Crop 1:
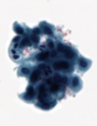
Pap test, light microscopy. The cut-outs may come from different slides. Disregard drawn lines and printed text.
Finding: parabasal cell(s)
Category: normal cellular component
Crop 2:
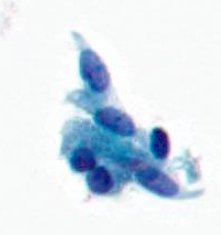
Finding: endocervical cell(s)
Category: normal cellular component
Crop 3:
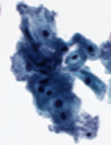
Finding: Gardnerella vaginalis (shift in flora suggestive of bacterial vaginosis)
Category: organism
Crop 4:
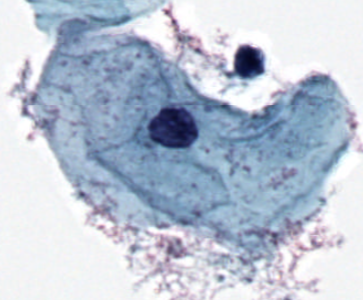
Finding: Gardnerella vaginalis (shift in flora suggestive of bacterial vaginosis)
Category: organism
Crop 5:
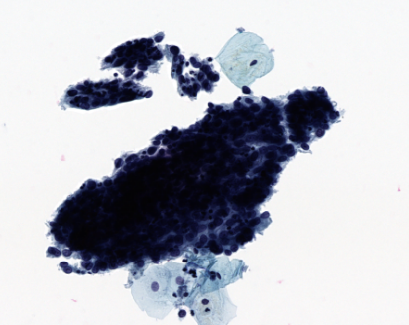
Finding: ASC-H
Category: epithelial cell abnormality, squamous